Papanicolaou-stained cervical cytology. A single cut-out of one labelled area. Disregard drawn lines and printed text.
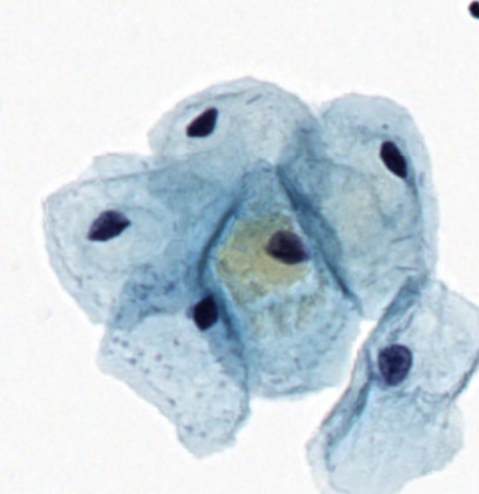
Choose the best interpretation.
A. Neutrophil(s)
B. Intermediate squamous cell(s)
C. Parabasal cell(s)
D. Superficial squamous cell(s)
D. Superficial squamous cell(s)